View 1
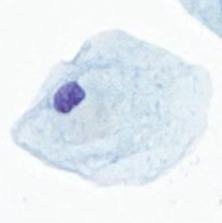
Pap test, light microscopy.
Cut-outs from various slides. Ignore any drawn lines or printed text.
Seen here: intermediate squamous cell(s) (category: normal cellular component).
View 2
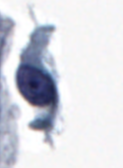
Endocervical glandular cell(s). Category: normal cellular component.